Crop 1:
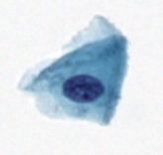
Cervical Pap test under the microscope.
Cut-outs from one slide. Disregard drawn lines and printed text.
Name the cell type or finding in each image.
The finding here is intermediate squamous cell(s).
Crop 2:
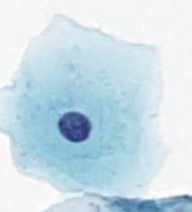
This shows intermediate squamous cell(s).
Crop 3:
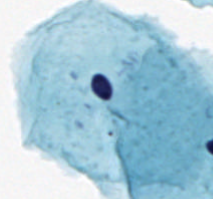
Superficial squamous cell(s). Category: normal cellular component.
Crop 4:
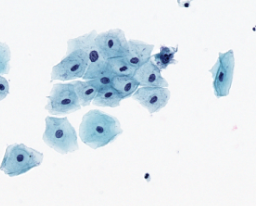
Seen here: intermediate squamous cell(s) (category: normal cellular component).
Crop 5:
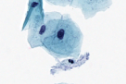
The finding here is superficial squamous cell(s).